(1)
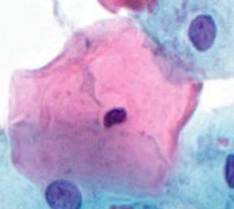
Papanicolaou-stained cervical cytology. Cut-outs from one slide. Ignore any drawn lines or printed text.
{"finding": "superficial squamous cell(s)", "category": "normal cellular component"}
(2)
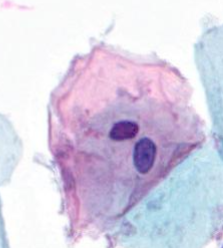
{"finding": "ASC-US", "category": "epithelial cell abnormality, squamous"}
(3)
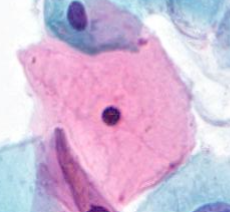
{"finding": "superficial squamous cell(s)", "category": "normal cellular component"}
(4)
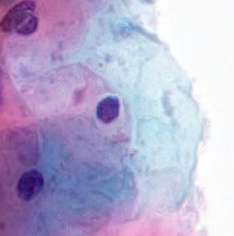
{"finding": "ASC-US", "category": "epithelial cell abnormality, squamous"}
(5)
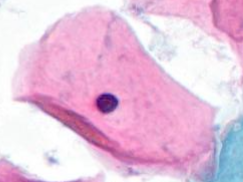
{"finding": "superficial squamous cell(s)", "category": "normal cellular component"}
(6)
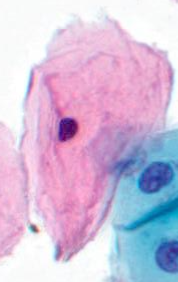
{"finding": "superficial squamous cell(s)", "category": "normal cellular component"}